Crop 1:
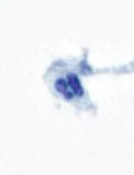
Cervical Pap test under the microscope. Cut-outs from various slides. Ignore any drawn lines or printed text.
{"finding": "neutrophil(s)"}
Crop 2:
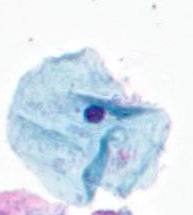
{"finding": "superficial squamous cell(s)", "category": "normal cellular component"}
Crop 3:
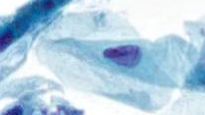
{"finding": "intermediate squamous cell(s)", "category": "normal cellular component"}
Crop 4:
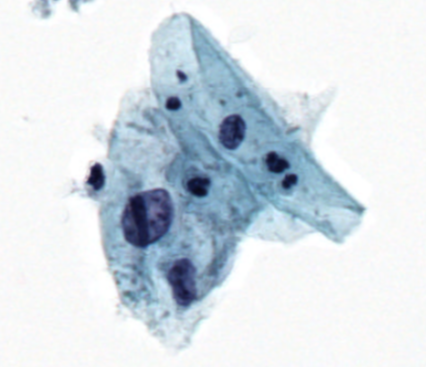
{"finding": "LSIL", "category": "epithelial cell abnormality, squamous"}
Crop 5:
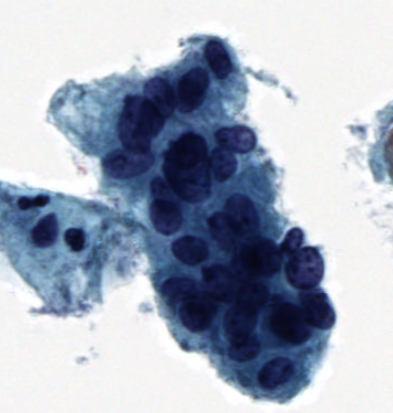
{"finding": "ASC-H", "category": "epithelial cell abnormality, squamous"}
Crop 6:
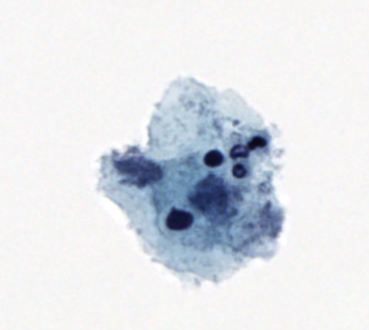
{"finding": "intermediate squamous cell(s)", "category": "normal cellular component"}